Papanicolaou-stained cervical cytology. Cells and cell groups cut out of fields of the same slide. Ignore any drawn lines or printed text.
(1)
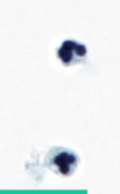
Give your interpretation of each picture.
Read as neutrophil(s).
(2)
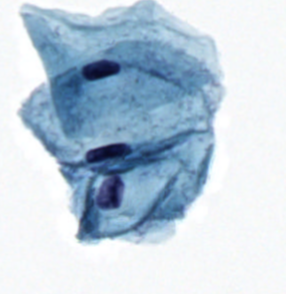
Interpretation: intermediate squamous cell(s).
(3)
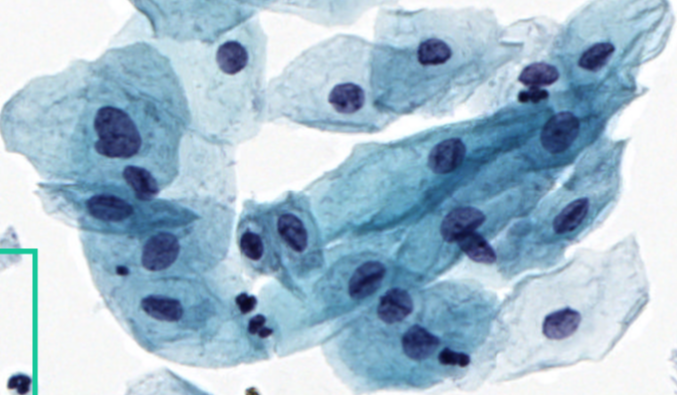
Intermediate squamous cell(s).
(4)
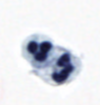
This shows neutrophil(s).